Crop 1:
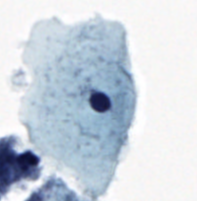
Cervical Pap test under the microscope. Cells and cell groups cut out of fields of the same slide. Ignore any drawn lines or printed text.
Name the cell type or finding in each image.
This shows intermediate squamous cell(s).
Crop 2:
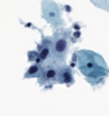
Interpretation: ASC-H.
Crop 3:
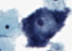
Seen here: Gardnerella vaginalis (category: organism).
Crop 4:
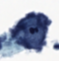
Gardnerella vaginalis. Category: organism.
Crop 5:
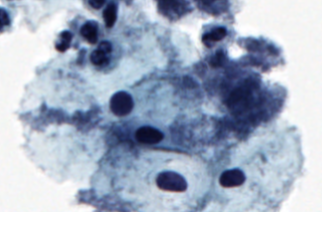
Seen here: intermediate squamous cell(s) (category: normal cellular component).
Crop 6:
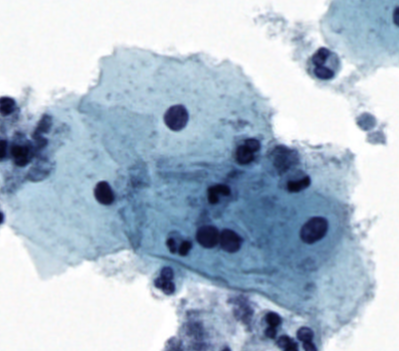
Read as intermediate squamous cell(s).